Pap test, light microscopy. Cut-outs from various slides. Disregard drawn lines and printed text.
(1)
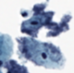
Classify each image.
The finding here is Gardnerella vaginalis (shift in flora suggestive of bacterial vaginosis).
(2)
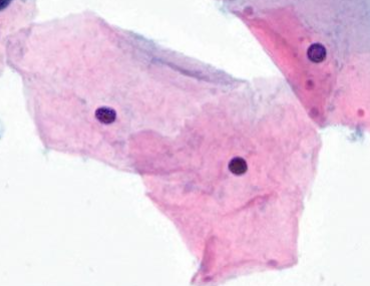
This shows superficial squamous cell(s).
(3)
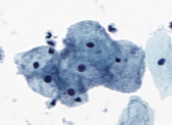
The finding here is Gardnerella vaginalis (shift in flora suggestive of bacterial vaginosis).
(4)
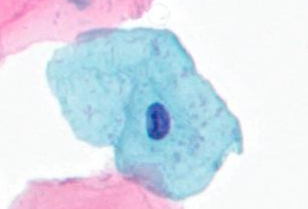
Intermediate squamous cell(s). Category: normal cellular component.
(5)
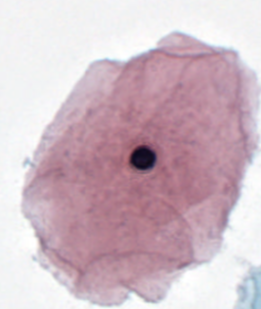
Superficial squamous cell(s).